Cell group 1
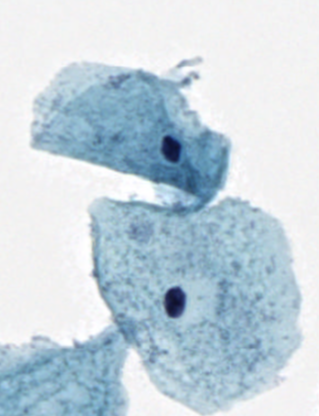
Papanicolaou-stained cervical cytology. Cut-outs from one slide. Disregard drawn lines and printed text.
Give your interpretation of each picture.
Read as superficial squamous cell(s).
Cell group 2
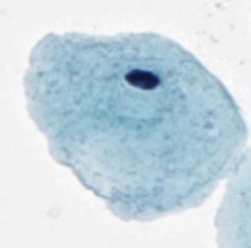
Read as superficial squamous cell(s).
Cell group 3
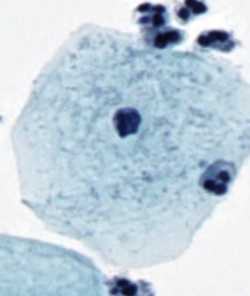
Superficial squamous cell(s).